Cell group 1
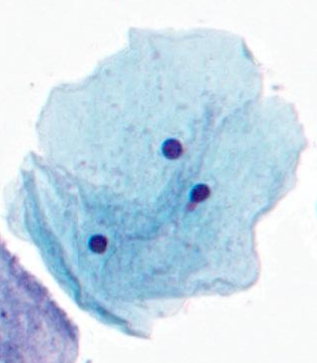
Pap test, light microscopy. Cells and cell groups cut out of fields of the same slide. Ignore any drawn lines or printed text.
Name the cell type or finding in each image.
Read as superficial squamous cell(s).
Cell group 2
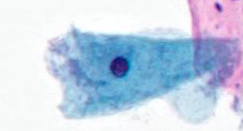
Gardnerella vaginalis.
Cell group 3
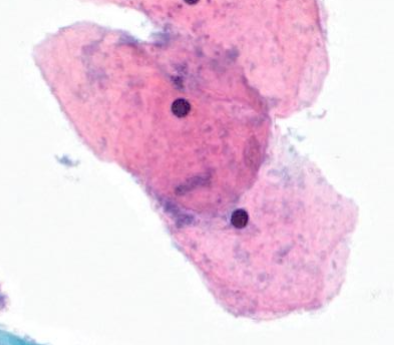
This shows superficial squamous cell(s).
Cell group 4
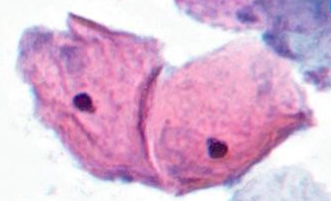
Interpretation: superficial squamous cell(s).
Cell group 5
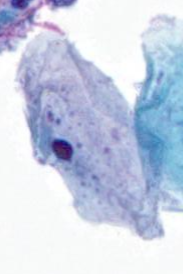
Read as superficial squamous cell(s).